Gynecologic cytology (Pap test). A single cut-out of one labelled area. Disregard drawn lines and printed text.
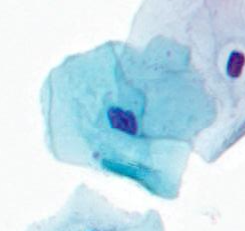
Finding: intermediate squamous cell(s)
Category: normal cellular component